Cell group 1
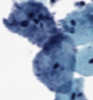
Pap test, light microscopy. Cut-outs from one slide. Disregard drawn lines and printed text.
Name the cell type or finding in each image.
Shift in flora suggestive of bacterial vaginosis.
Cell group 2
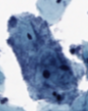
The finding here is shift in flora suggestive of bacterial vaginosis.
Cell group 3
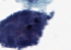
Interpretation: shift in flora suggestive of bacterial vaginosis.
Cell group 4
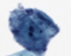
Shift in flora suggestive of bacterial vaginosis.
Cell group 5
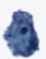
Interpretation: shift in flora suggestive of bacterial vaginosis.
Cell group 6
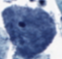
The finding here is shift in flora suggestive of bacterial vaginosis.